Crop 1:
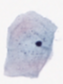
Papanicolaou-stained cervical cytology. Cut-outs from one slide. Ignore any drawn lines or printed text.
Read as superficial squamous cell(s).
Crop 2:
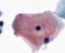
This shows superficial squamous cell(s).
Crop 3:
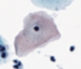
Interpretation: superficial squamous cell(s).
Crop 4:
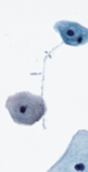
Candida spp.
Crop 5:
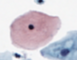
Read as superficial squamous cell(s).
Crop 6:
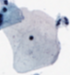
The finding here is superficial squamous cell(s).